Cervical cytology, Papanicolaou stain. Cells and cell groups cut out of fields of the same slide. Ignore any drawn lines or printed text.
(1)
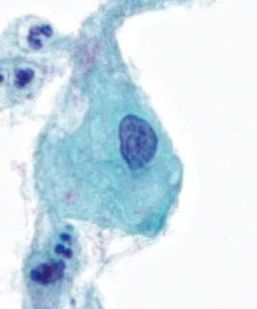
This shows ASC-US.
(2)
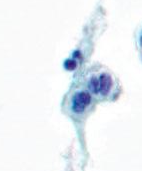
Interpretation: polymorphonuclear neutrophil(s).
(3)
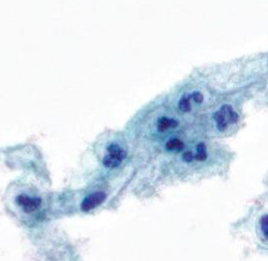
The finding here is polymorphonuclear neutrophil(s).
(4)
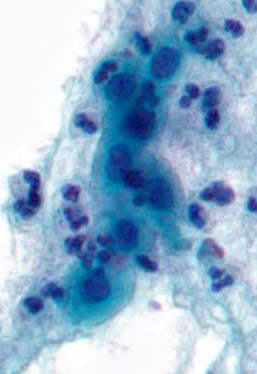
Read as squamous metaplasia.
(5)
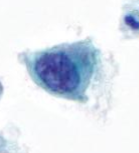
High-grade squamous intraepithelial lesion (HSIL).